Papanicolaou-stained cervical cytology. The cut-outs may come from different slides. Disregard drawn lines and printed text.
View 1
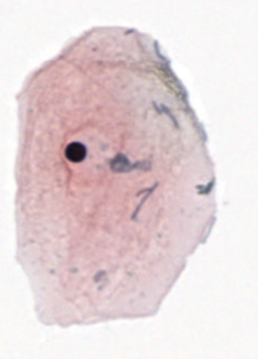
Finding: superficial squamous cell(s)
Category: normal cellular component
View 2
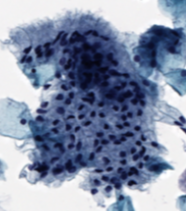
Finding: endocervical glandular cell(s)
Category: normal cellular component
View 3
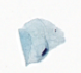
Finding: intermediate squamous cell(s)
Category: normal cellular component
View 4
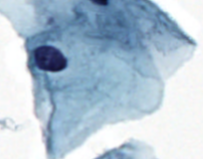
Finding: intermediate squamous cell(s)
Category: normal cellular component
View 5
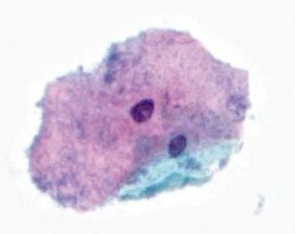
Finding: superficial squamous cell(s)
Category: normal cellular component